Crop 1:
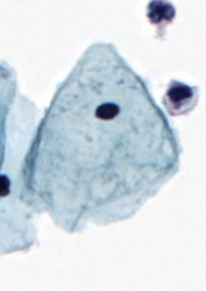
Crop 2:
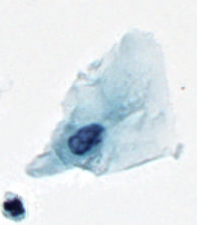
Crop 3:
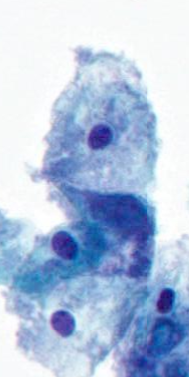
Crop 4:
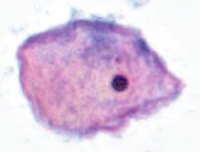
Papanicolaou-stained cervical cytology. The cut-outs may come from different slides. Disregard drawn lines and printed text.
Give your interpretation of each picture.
Crop 1: superficial squamous cell(s)
Crop 2: intermediate squamous cell(s)
Crop 3: shift in flora suggestive of bacterial vaginosis
Crop 4: superficial squamous cell(s)